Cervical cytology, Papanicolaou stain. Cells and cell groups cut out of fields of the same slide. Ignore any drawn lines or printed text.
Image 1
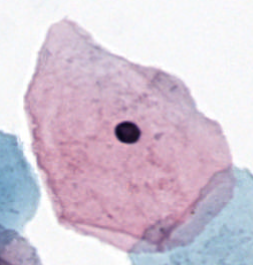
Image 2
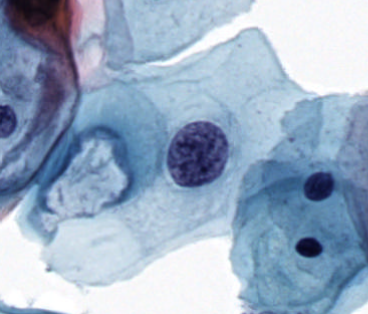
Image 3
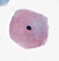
Image 1: superficial squamous cell(s)
Image 2: low-grade squamous intraepithelial lesion (LSIL)
Image 3: superficial squamous cell(s)